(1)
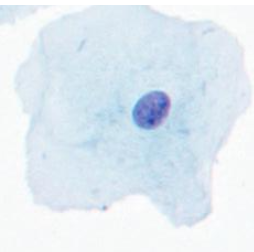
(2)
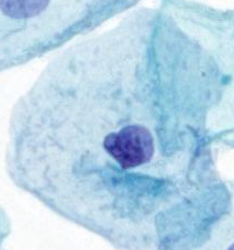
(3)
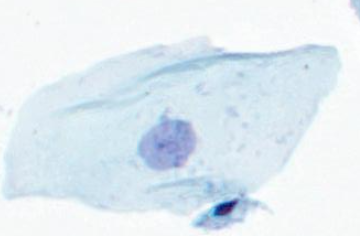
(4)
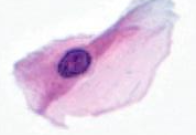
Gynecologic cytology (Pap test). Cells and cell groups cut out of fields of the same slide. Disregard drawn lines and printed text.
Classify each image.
Image 1: intermediate squamous cell(s)
Image 2: intermediate squamous cell(s)
Image 3: intermediate squamous cell(s)
Image 4: intermediate squamous cell(s)